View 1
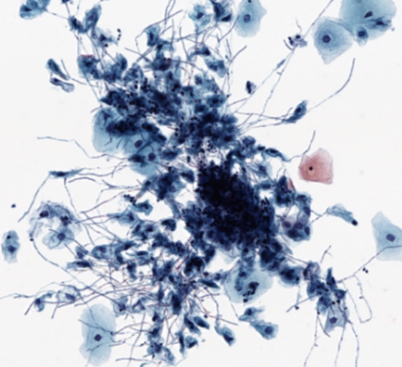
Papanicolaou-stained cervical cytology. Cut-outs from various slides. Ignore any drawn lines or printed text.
This shows fungal organisms morphologically consistent with Candida spp.
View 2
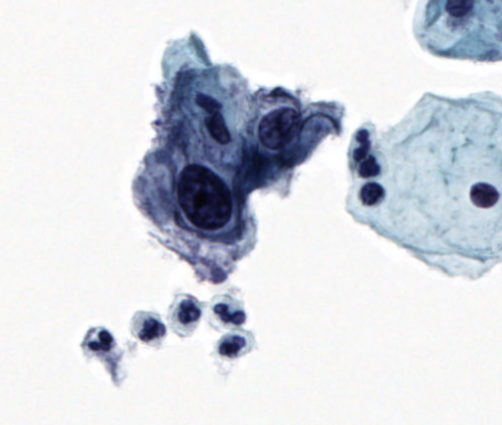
Interpretation: LSIL.
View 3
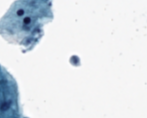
Trichomonas vaginalis.
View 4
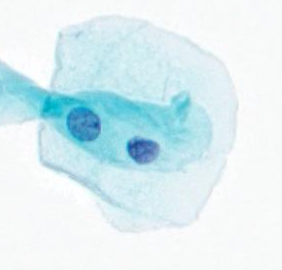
Seen here: intermediate squamous cell(s) (category: normal cellular component).
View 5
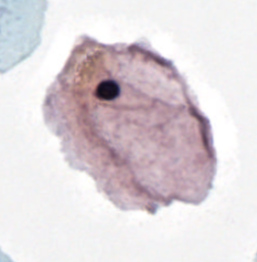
Interpretation: superficial squamous cell(s).
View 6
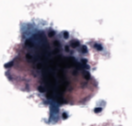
Gardnerella vaginalis. Category: organism.
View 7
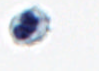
This shows polymorphonuclear neutrophil(s).
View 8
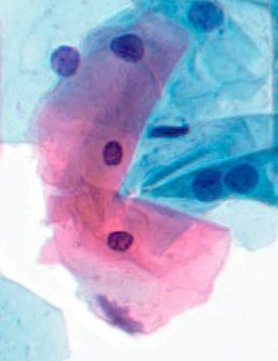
Read as superficial squamous cell(s).